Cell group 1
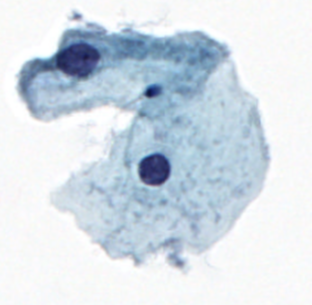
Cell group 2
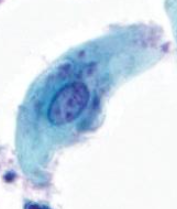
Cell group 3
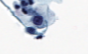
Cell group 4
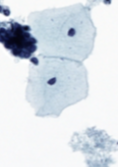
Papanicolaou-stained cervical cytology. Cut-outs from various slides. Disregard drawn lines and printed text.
Cell group 1: intermediate squamous cell(s)
Cell group 2: atypical squamous cells, cannot exclude HSIL (ASC-H)
Cell group 3: atypical squamous cells, cannot exclude HSIL (ASC-H)
Cell group 4: superficial squamous cell(s)